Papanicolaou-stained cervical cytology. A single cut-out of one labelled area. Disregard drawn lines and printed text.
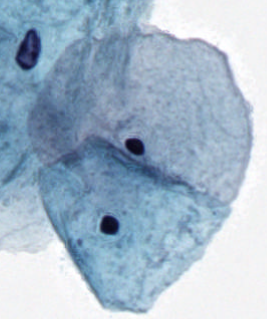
{"finding": "superficial squamous cell(s)", "category": "normal cellular component"}